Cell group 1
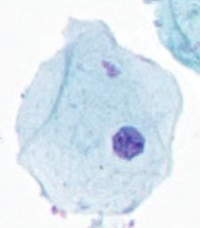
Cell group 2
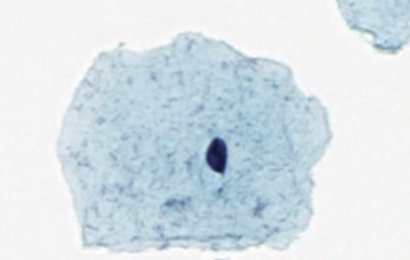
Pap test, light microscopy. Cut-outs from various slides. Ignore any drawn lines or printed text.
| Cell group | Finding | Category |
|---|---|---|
| 1 | intermediate squamous cell(s) | normal cellular component |
| 2 | superficial squamous cell(s) | normal cellular component |